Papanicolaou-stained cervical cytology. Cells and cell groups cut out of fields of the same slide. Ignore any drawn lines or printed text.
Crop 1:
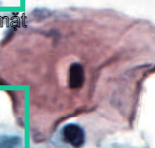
{"finding": "superficial squamous cell(s)", "category": "normal cellular component"}
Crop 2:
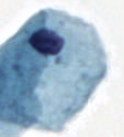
{"finding": "intermediate squamous cell(s)", "category": "normal cellular component"}